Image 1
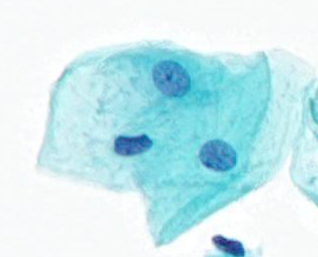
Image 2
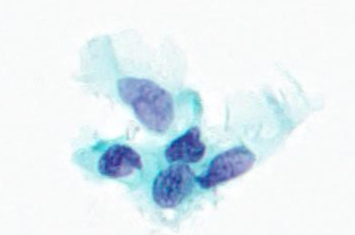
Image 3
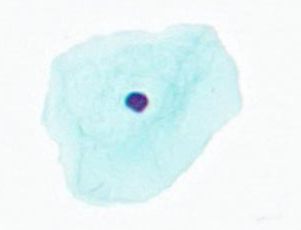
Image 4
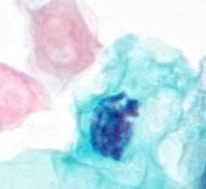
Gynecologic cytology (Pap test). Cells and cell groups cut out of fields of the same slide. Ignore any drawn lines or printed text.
{"image_1": "intermediate squamous cell(s)", "image_2": "ASC-H", "image_3": "superficial squamous cell(s)", "image_4": "ASC-US"}